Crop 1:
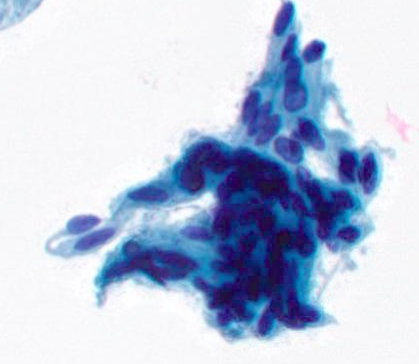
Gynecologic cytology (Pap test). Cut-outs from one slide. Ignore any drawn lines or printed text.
Parabasal cell(s).
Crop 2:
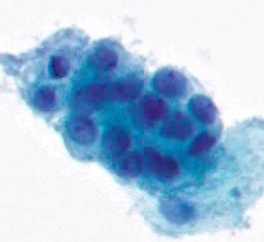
This shows parabasal cell(s).